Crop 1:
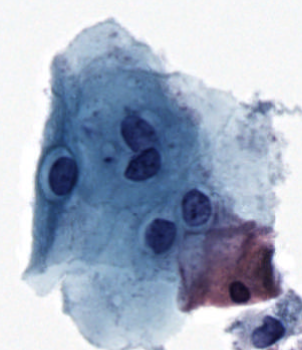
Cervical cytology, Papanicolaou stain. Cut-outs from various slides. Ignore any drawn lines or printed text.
Finding: intermediate squamous cell(s)
Category: normal cellular component
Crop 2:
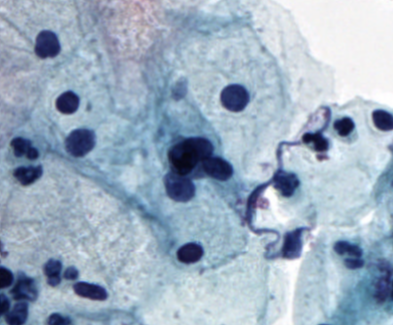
Finding: intermediate squamous cell(s)
Category: normal cellular component
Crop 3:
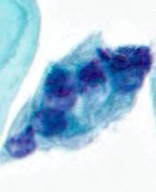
Finding: endocervical glandular cell(s)
Category: normal cellular component
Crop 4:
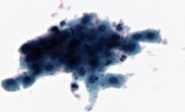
Finding: parabasal cell(s)
Category: normal cellular component
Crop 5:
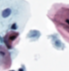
Finding: Trichomonas vaginalis
Category: organism
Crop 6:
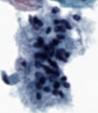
Finding: endocervical glandular cell(s)
Category: normal cellular component